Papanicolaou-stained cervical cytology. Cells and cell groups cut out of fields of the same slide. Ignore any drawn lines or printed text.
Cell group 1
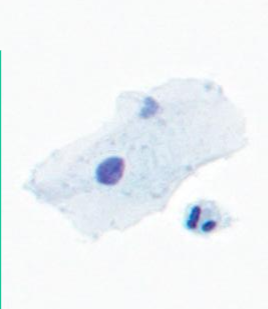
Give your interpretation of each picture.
Intermediate squamous cell(s).
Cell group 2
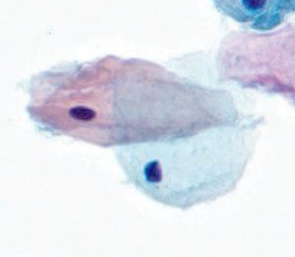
Superficial squamous cell(s).
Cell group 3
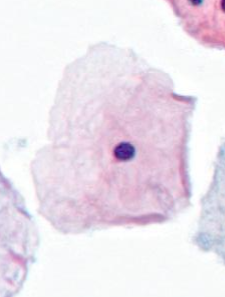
The finding here is superficial squamous cell(s).
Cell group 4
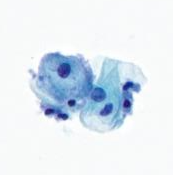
Interpretation: ASC-US.
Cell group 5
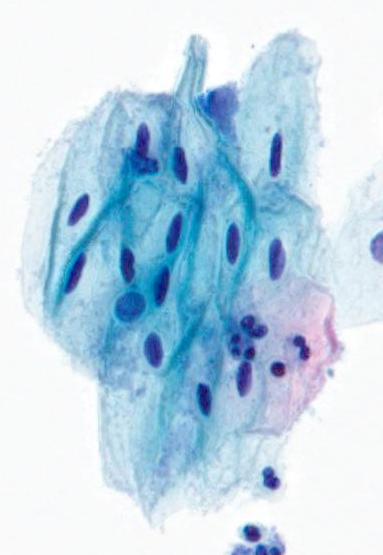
Seen here: intermediate squamous cell(s) (category: normal cellular component).